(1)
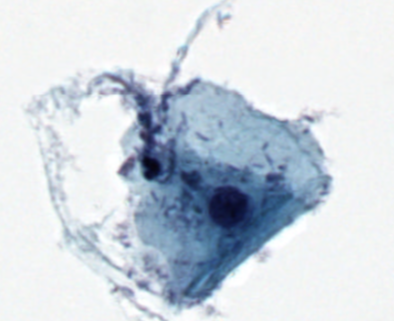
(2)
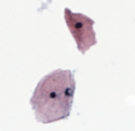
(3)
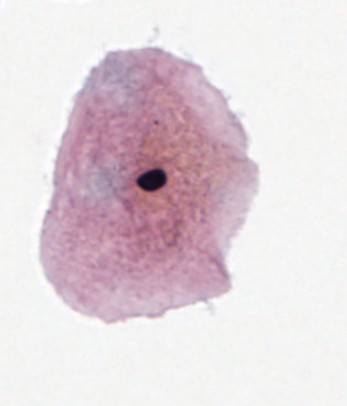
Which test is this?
Cervical cytology, Papanicolaou stain.
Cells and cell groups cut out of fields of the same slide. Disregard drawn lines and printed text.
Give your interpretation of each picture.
Image 1: intermediate squamous cell(s)
Image 2: superficial squamous cell(s)
Image 3: superficial squamous cell(s)